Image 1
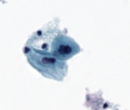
Pap test, light microscopy.
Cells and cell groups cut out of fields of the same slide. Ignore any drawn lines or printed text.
Seen here: low-grade squamous intraepithelial lesion (LSIL) (category: epithelial cell abnormality, squamous).
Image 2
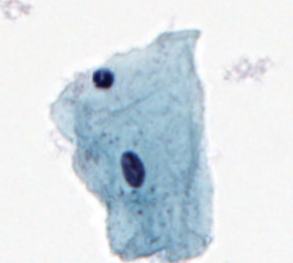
The finding here is intermediate squamous cell(s).
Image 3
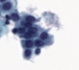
This shows endocervical cell(s).
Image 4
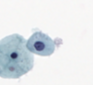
ASC-US.
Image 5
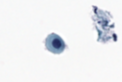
Seen here: parabasal cell(s) (category: normal cellular component).
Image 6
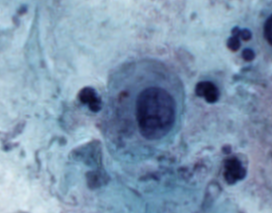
Seen here: low-grade squamous intraepithelial lesion (LSIL) (category: epithelial cell abnormality, squamous).
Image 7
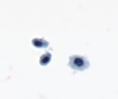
Read as parabasal cell(s).
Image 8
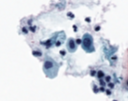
Low-grade squamous intraepithelial lesion (LSIL). Category: epithelial cell abnormality, squamous.